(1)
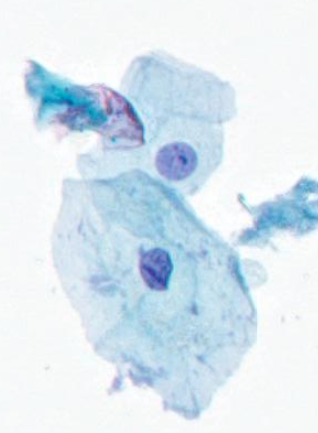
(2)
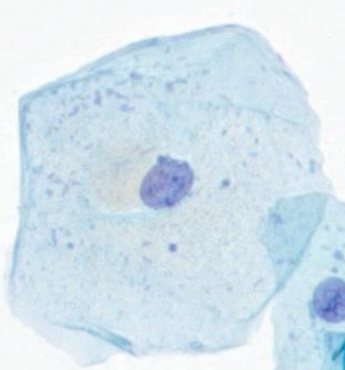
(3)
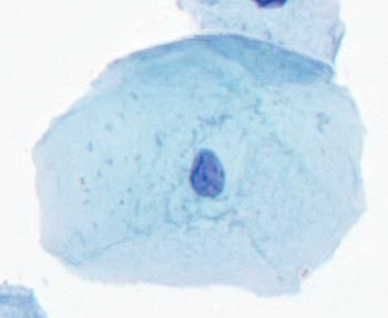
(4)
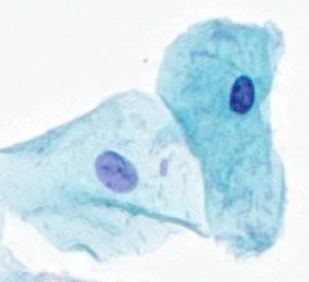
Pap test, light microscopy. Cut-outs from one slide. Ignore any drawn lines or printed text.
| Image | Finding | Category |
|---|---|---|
| 1 | intermediate squamous cell(s) | normal cellular component |
| 2 | intermediate squamous cell(s) | normal cellular component |
| 3 | intermediate squamous cell(s) | normal cellular component |
| 4 | intermediate squamous cell(s) | normal cellular component |